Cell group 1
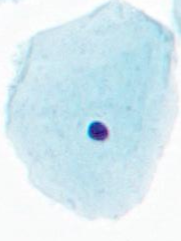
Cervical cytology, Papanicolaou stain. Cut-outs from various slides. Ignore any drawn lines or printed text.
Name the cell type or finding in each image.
Seen here: superficial squamous cell(s) (category: normal cellular component).
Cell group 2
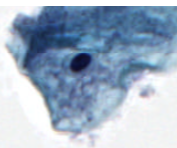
This shows superficial squamous cell(s).
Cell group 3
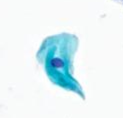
The finding here is intermediate squamous cell(s).
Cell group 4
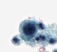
The finding here is atypical squamous cells, cannot exclude HSIL (ASC-H).
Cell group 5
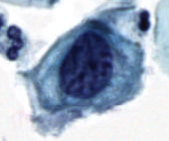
This shows HSIL.
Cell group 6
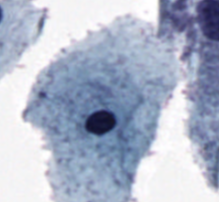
Read as superficial squamous cell(s).